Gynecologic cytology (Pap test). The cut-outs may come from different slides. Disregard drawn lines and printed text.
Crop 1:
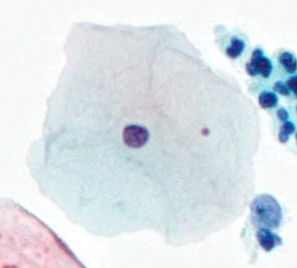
Superficial squamous cell(s).
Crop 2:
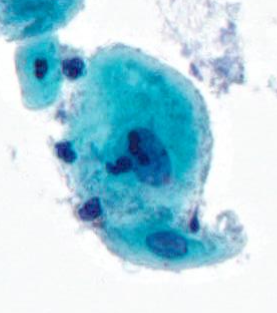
Seen here: squamous metaplasia (category: non-neoplastic finding).
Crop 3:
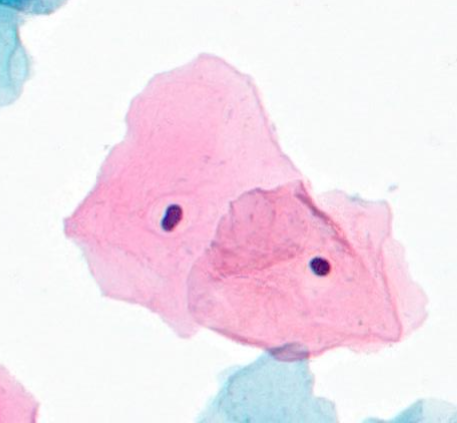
This shows superficial squamous cell(s).
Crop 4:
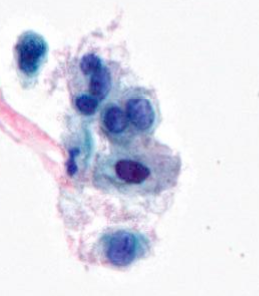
High-grade squamous intraepithelial lesion (HSIL). Category: epithelial cell abnormality, squamous.
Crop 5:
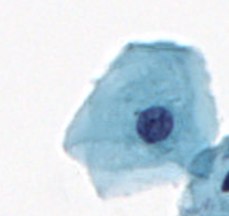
Interpretation: intermediate squamous cell(s).
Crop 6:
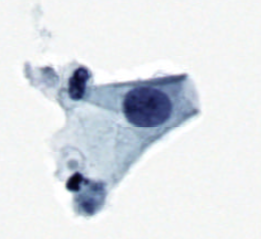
The finding here is squamous cell(s) with repair.
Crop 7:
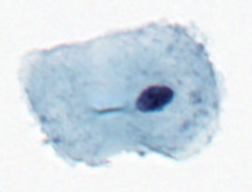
Intermediate squamous cell(s). Category: normal cellular component.
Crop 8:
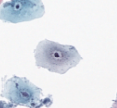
This shows squamous cell(s) with a perinuclear halo.